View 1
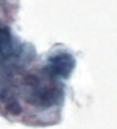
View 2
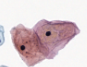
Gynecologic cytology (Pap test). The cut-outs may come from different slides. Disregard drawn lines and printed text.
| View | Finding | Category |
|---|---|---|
| 1 | Trichomonas vaginalis | organism |
| 2 | superficial squamous cell(s) | normal cellular component |